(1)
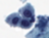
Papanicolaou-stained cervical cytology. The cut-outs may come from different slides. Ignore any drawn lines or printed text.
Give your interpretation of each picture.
This shows squamous metaplasia.
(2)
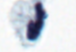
The finding here is neutrophil(s).
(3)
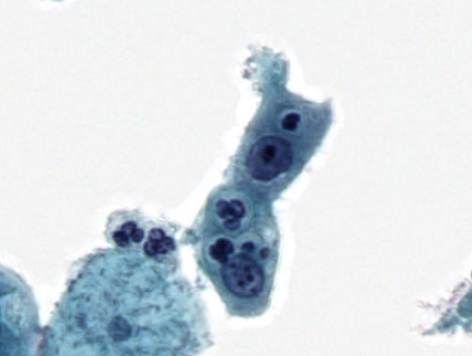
Seen here: squamous metaplasia (category: non-neoplastic finding).
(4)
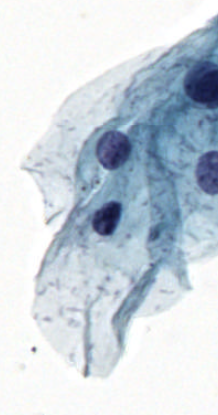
This shows intermediate squamous cell(s).
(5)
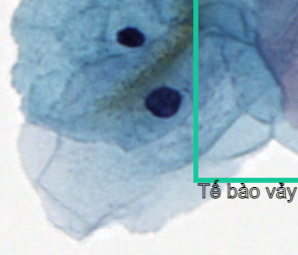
Intermediate squamous cell(s). Category: normal cellular component.
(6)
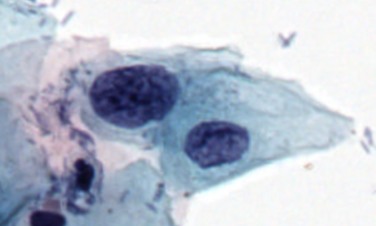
LSIL. Category: epithelial cell abnormality, squamous.